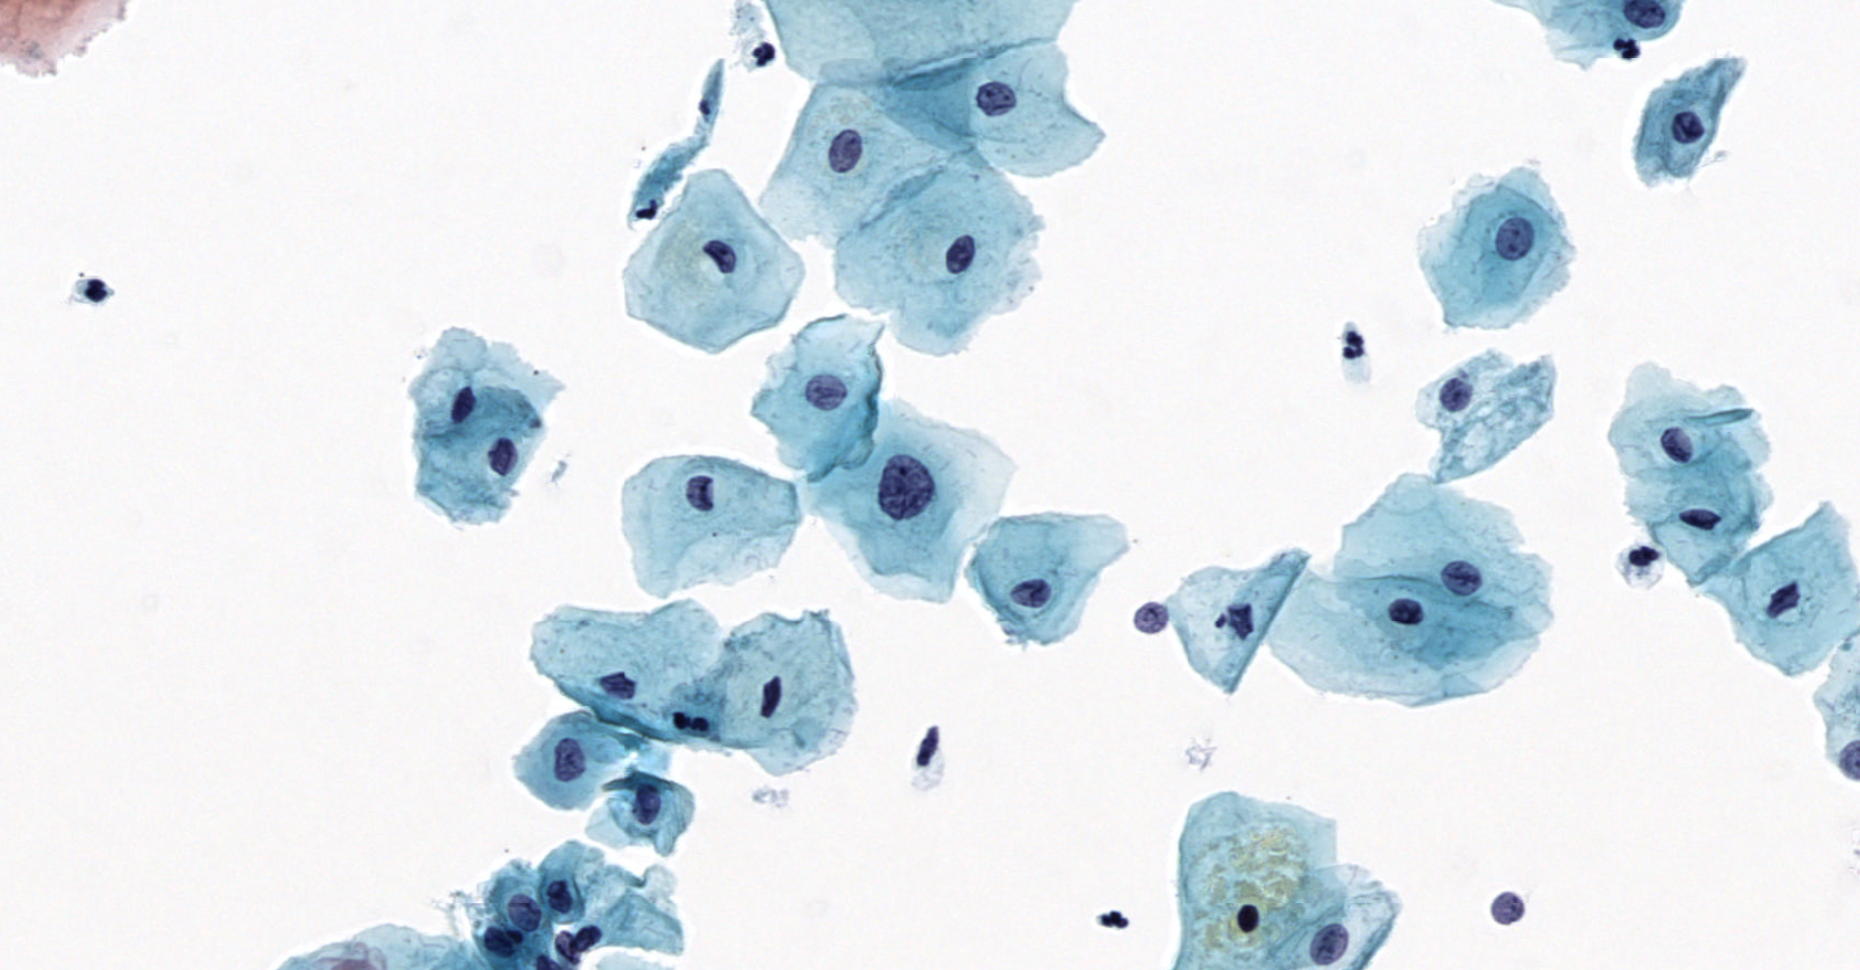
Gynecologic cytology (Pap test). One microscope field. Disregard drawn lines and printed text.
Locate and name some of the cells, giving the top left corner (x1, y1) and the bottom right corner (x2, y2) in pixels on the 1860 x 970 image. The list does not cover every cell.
1. Intermediate squamous cell(s): x1=310, y1=294, x2=599, y2=615
2. ASC-US: x1=729, y1=340, x2=1070, y2=638
3. Intermediate squamous cell(s): x1=750, y1=1, x2=1154, y2=318
4. Intermediate squamous cell(s): x1=1600, y1=357, x2=1860, y2=713